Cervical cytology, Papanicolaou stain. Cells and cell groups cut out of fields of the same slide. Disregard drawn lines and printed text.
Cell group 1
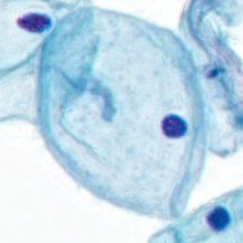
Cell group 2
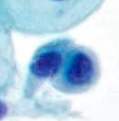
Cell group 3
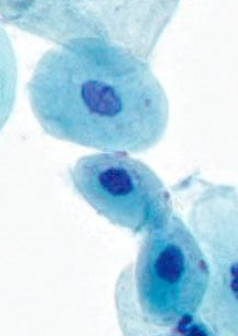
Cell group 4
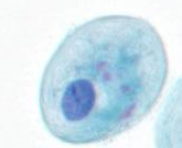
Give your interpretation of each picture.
Cell group 1: intermediate squamous cell(s)
Cell group 2: ASC-H
Cell group 3: squamous metaplasia
Cell group 4: intermediate squamous cell(s)